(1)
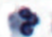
Papanicolaou-stained cervical cytology.
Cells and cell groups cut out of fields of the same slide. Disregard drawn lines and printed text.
Read as neutrophil(s).
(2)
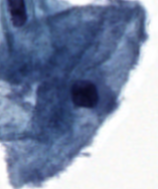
Interpretation: intermediate squamous cell(s).
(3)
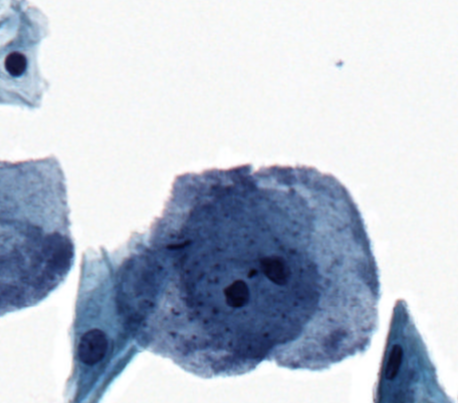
Interpretation: intermediate squamous cell(s).
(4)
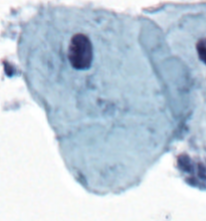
Superficial squamous cell(s).
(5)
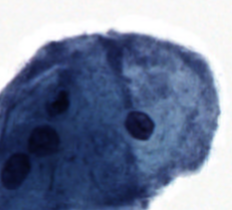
This shows intermediate squamous cell(s).
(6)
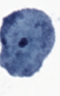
Interpretation: Gardnerella vaginalis.